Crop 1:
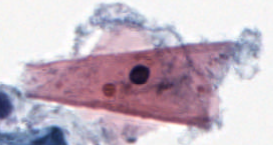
Papanicolaou-stained cervical cytology.
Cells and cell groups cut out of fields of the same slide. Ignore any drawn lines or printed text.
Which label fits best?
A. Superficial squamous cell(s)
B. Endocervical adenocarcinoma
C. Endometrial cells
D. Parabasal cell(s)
A. Superficial squamous cell(s)
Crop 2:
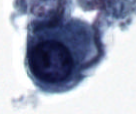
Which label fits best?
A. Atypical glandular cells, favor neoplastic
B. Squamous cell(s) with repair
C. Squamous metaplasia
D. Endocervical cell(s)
D. Endocervical cell(s)
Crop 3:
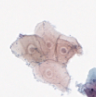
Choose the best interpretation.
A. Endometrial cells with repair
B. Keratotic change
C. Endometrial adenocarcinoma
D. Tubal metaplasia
B. Keratotic change